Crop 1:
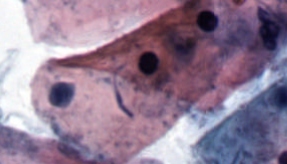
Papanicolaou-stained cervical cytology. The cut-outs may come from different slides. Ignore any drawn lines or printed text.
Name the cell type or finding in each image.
Read as superficial squamous cell(s).
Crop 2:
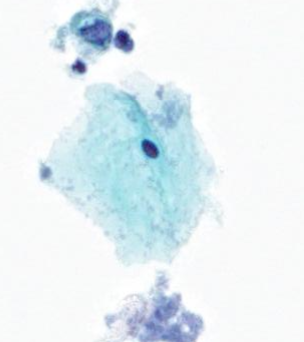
Interpretation: superficial squamous cell(s).
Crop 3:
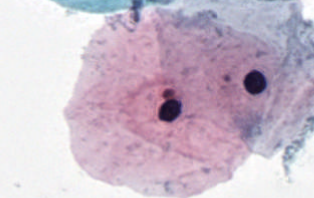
Seen here: superficial squamous cell(s) (category: normal cellular component).
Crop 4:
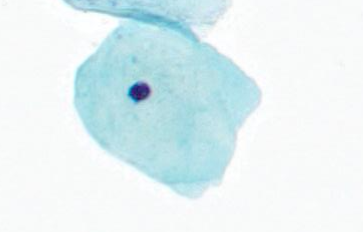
Interpretation: superficial squamous cell(s).
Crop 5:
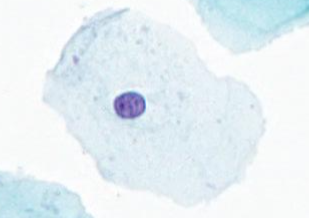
Intermediate squamous cell(s).
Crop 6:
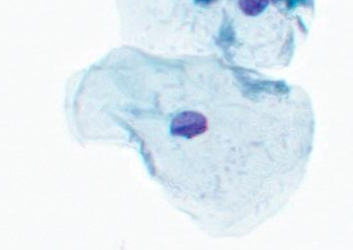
ASC-US.